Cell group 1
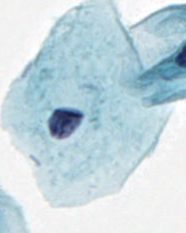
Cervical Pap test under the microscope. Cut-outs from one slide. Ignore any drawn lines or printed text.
Seen here: intermediate squamous cell(s) (category: normal cellular component).
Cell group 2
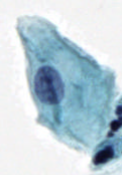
This shows intermediate squamous cell(s).
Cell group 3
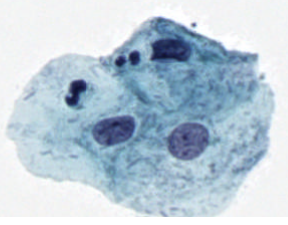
Seen here: intermediate squamous cell(s) (category: normal cellular component).